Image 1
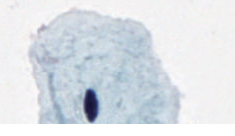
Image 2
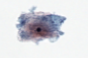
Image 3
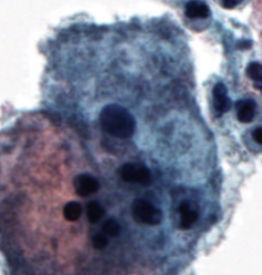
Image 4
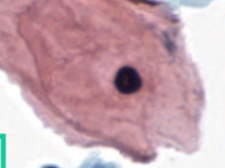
Gynecologic cytology (Pap test).
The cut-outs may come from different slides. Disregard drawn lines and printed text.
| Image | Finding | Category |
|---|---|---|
| 1 | intermediate squamous cell(s) | normal cellular component |
| 2 | Gardnerella vaginalis (shift in flora suggestive of bacterial vaginosis) | organism |
| 3 | intermediate squamous cell(s) | normal cellular component |
| 4 | superficial squamous cell(s) | normal cellular component |